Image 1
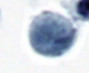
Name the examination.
Cervical Pap test under the microscope.
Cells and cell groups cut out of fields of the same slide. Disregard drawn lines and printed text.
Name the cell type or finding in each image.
Interpretation: Trichomonas vaginalis.
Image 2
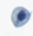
The finding here is parabasal cell(s).
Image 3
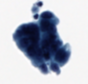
Interpretation: endocervical cells with repair.
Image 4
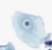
Interpretation: squamous cell(s) with a perinuclear halo.
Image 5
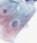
Squamous cell(s) with a perinuclear halo.
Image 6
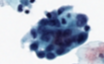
Endocervical glandular cell(s).